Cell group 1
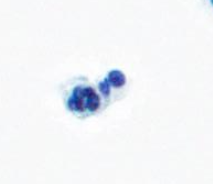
Cervical Pap test under the microscope.
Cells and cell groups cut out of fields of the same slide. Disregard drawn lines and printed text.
Neutrophil(s).
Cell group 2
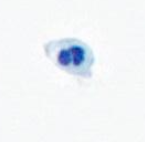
Interpretation: neutrophil(s).
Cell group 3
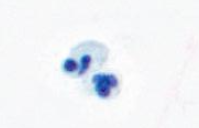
Interpretation: neutrophil(s).
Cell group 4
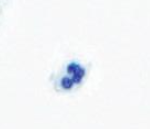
This shows neutrophil(s).